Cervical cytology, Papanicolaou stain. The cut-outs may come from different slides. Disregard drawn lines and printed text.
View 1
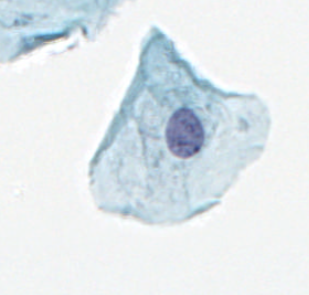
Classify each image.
Interpretation: intermediate squamous cell(s).
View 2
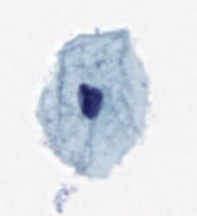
This shows superficial squamous cell(s).
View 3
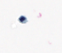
Neutrophil(s).